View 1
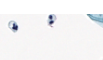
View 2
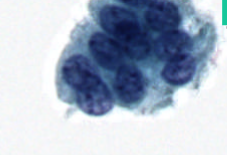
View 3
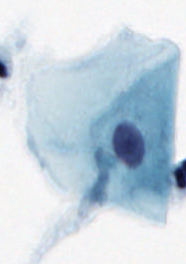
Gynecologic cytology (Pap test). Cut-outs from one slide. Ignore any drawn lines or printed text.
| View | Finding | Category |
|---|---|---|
| 1 | neutrophil(s) | - |
| 2 | endocervical cell(s) | normal cellular component |
| 3 | intermediate squamous cell(s) | normal cellular component |